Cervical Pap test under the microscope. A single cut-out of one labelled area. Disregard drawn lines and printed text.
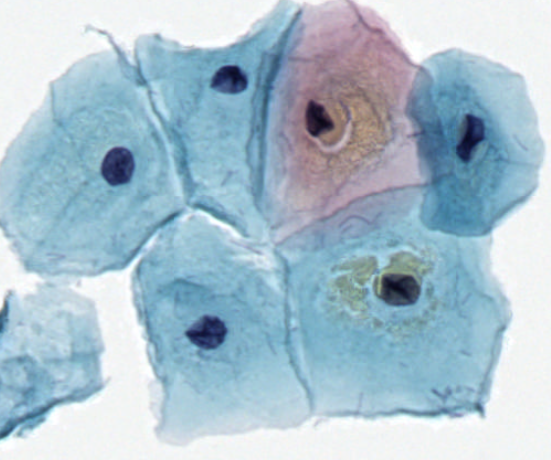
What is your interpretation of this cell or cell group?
Intermediate squamous cell(s).